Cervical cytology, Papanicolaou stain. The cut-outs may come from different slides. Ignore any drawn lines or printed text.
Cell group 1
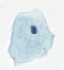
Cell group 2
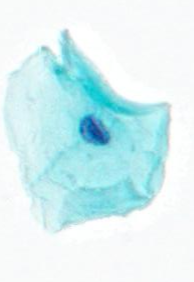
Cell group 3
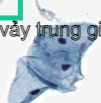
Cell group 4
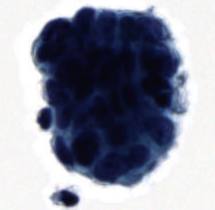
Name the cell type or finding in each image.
Cell group 1: intermediate squamous cell(s)
Cell group 2: intermediate squamous cell(s)
Cell group 3: intermediate squamous cell(s)
Cell group 4: endometrial cells